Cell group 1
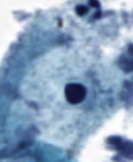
Gynecologic cytology (Pap test).
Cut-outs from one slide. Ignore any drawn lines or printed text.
Seen here: superficial squamous cell(s) (category: normal cellular component).
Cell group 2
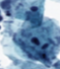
Gardnerella vaginalis. Category: organism.
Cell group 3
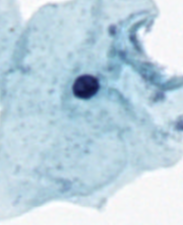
Seen here: superficial squamous cell(s) (category: normal cellular component).
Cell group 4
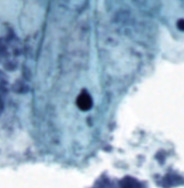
Interpretation: superficial squamous cell(s).
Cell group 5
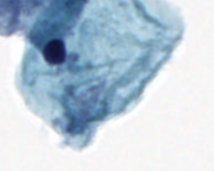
Interpretation: superficial squamous cell(s).
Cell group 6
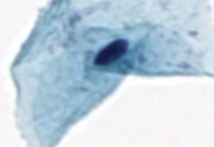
The finding here is superficial squamous cell(s).
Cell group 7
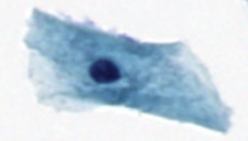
This shows superficial squamous cell(s).
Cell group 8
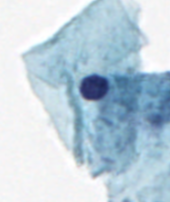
Intermediate squamous cell(s). Category: normal cellular component.